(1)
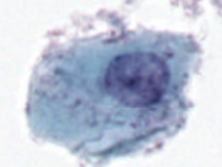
Papanicolaou-stained cervical cytology.
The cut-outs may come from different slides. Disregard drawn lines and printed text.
Read as ASC-US.
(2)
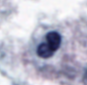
Neutrophil(s).